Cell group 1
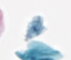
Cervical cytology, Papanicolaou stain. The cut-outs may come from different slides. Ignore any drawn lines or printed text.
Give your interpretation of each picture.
The finding here is Trichomonas vaginalis.
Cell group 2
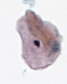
Seen here: superficial squamous cell(s) (category: normal cellular component).
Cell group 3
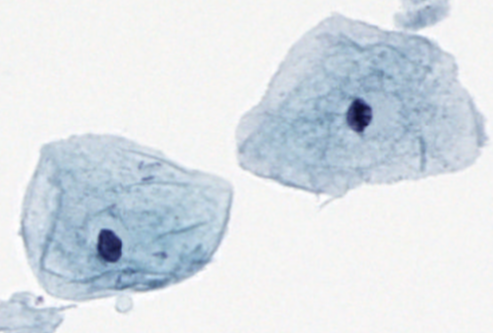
Intermediate squamous cell(s).
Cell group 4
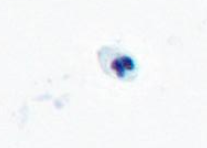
Interpretation: polymorphonuclear neutrophil(s).
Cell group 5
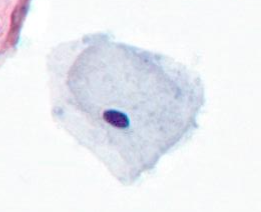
Interpretation: superficial squamous cell(s).
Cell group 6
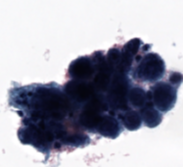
This shows cellular changes consistent with herpes simplex virus.
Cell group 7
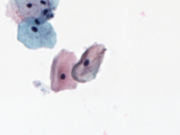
Superficial squamous cell(s). Category: normal cellular component.
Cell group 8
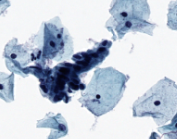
This shows endocervical cell(s).